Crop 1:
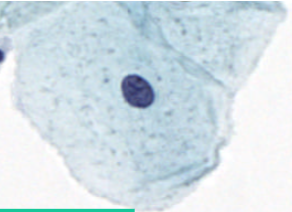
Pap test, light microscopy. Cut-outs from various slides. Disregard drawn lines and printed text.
Finding: intermediate squamous cell(s)
Category: normal cellular component
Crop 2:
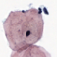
Finding: superficial squamous cell(s)
Category: normal cellular component
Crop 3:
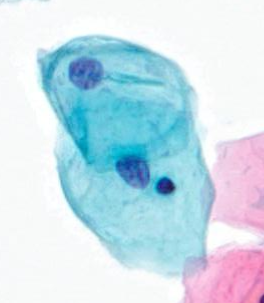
Finding: intermediate squamous cell(s)
Category: normal cellular component